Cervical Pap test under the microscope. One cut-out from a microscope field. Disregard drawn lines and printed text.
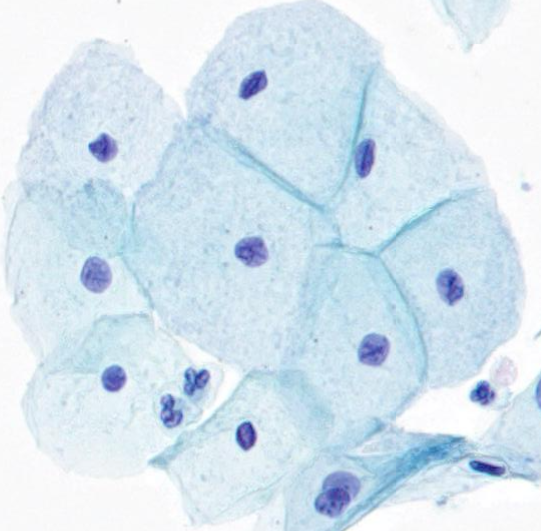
Finding: intermediate squamous cell(s)
Category: normal cellular component